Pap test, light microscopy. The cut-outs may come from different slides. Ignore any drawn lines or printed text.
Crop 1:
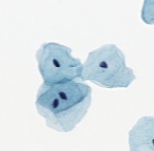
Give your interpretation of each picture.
Intermediate squamous cell(s).
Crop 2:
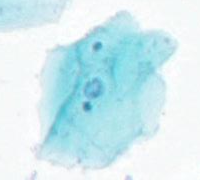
Read as intermediate squamous cell(s).
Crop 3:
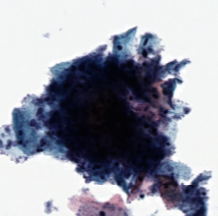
Read as Gardnerella vaginalis (shift in flora suggestive of bacterial vaginosis).
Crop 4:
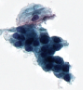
The finding here is endocervical glandular cell(s).